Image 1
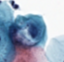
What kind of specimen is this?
Cervical Pap test under the microscope.
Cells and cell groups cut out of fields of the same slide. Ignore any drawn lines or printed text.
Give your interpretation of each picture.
The finding here is LSIL.
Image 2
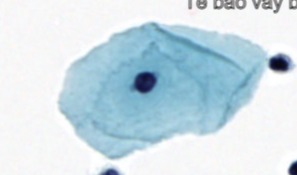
The finding here is superficial squamous cell(s).
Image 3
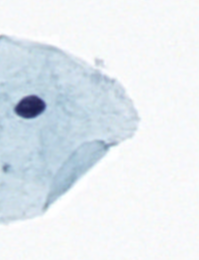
This shows intermediate squamous cell(s).